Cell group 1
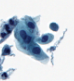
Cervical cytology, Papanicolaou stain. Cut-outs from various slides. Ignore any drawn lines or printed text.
Seen here: parabasal cell(s) (category: normal cellular component).
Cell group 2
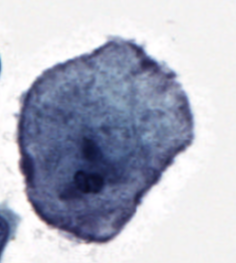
Interpretation: Gardnerella vaginalis.
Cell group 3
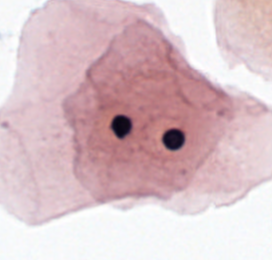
Superficial squamous cell(s). Category: normal cellular component.
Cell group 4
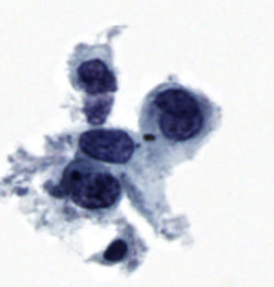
Read as HSIL.